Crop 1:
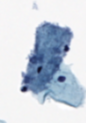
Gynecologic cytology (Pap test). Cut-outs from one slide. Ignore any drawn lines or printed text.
Finding: Gardnerella vaginalis
Category: organism
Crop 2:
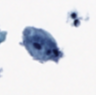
Finding: Gardnerella vaginalis
Category: organism
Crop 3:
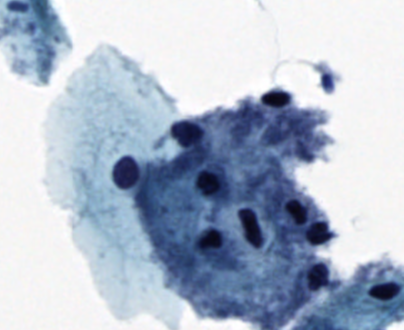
Finding: Gardnerella vaginalis
Category: organism